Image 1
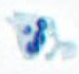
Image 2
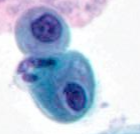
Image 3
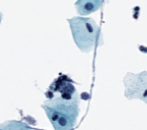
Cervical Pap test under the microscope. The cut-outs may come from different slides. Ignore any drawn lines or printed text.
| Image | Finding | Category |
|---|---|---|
| 1 | neutrophil(s) | - |
| 2 | squamous metaplasia | non-neoplastic finding |
| 3 | fungal organisms morphologically consistent with Candida spp. | organism |